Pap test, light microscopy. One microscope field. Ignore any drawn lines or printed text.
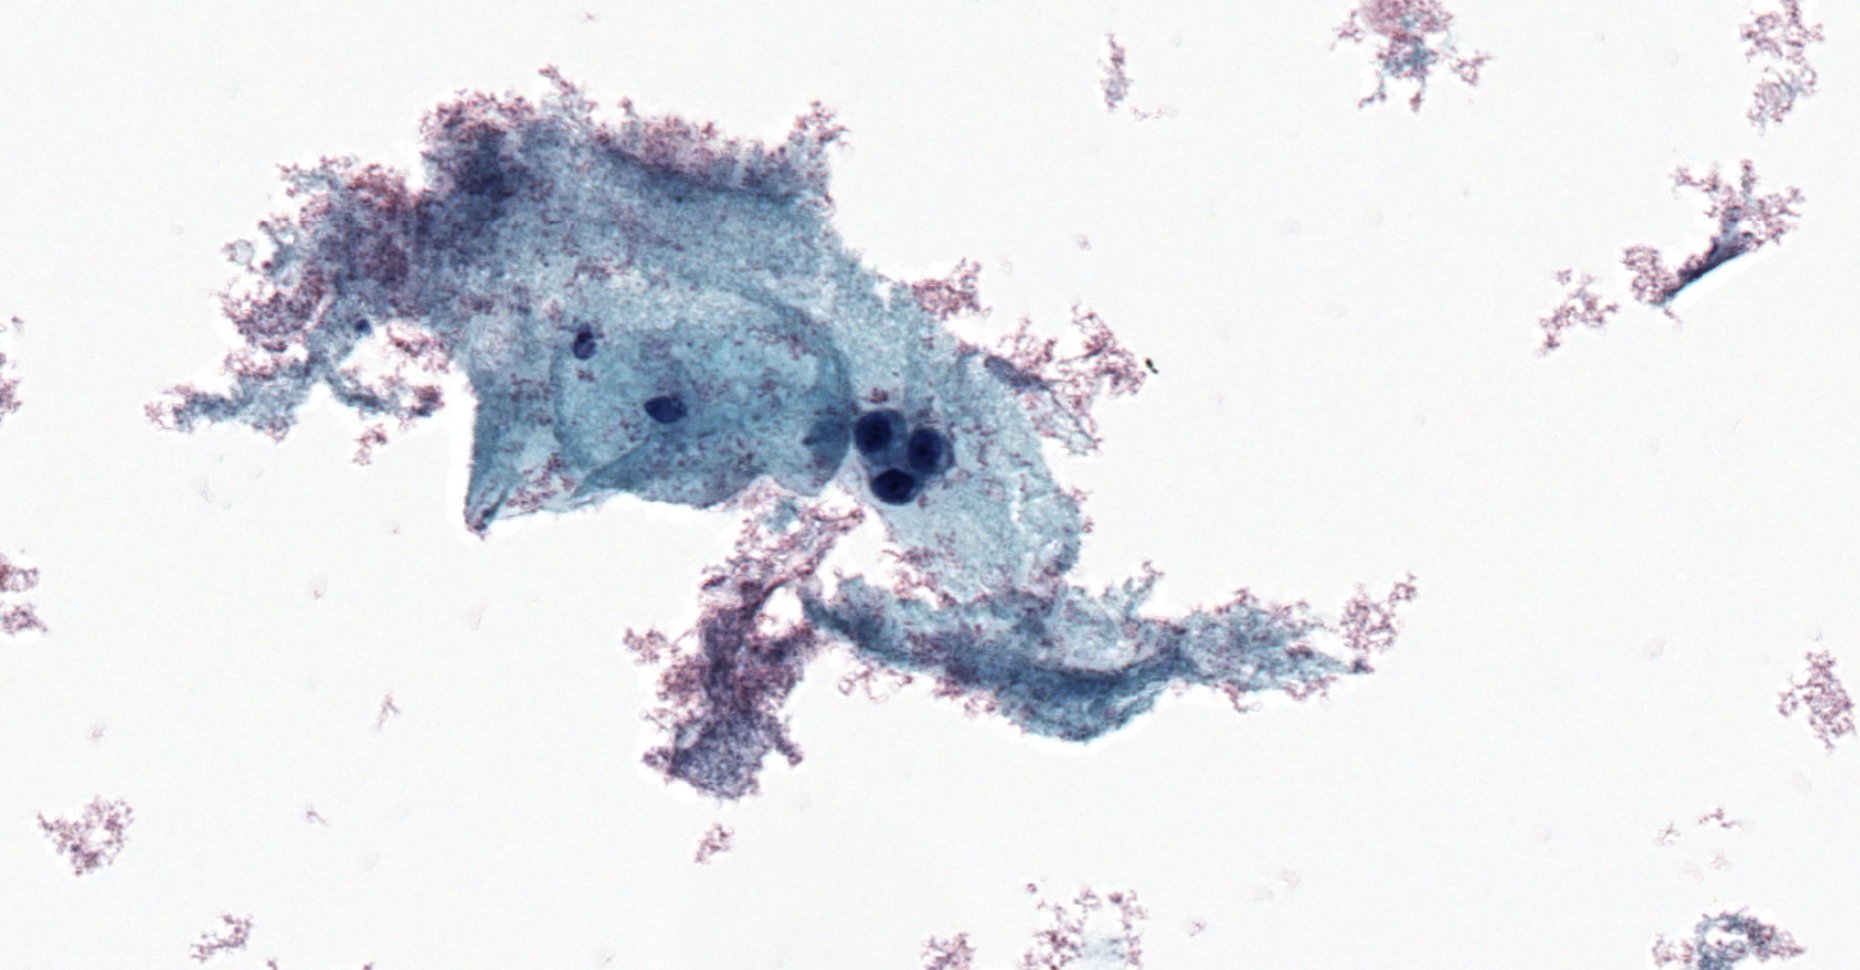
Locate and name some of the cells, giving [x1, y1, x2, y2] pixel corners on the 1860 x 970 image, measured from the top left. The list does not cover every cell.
- [308, 115, 833, 514]: intermediate squamous cell(s)